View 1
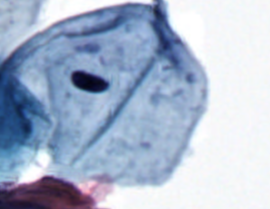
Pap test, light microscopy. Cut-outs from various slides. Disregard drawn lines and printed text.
{"finding": "superficial squamous cell(s)", "category": "normal cellular component"}
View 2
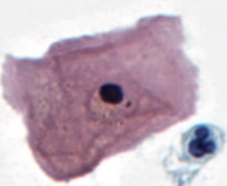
{"finding": "superficial squamous cell(s)", "category": "normal cellular component"}
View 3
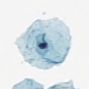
{"finding": "intermediate squamous cell(s)", "category": "normal cellular component"}
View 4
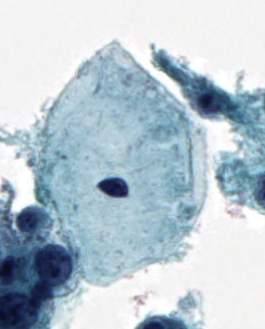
{"finding": "superficial squamous cell(s)", "category": "normal cellular component"}